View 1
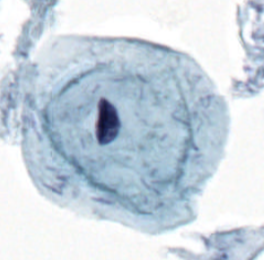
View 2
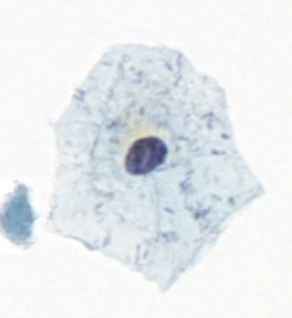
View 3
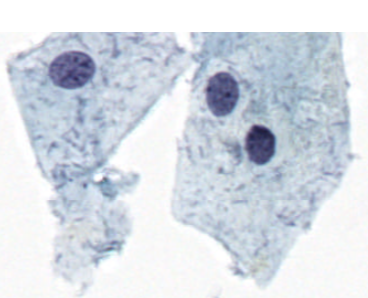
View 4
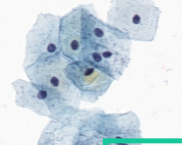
Pap test, light microscopy.
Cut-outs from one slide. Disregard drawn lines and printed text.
View 1: intermediate squamous cell(s)
View 2: intermediate squamous cell(s)
View 3: intermediate squamous cell(s)
View 4: intermediate squamous cell(s)